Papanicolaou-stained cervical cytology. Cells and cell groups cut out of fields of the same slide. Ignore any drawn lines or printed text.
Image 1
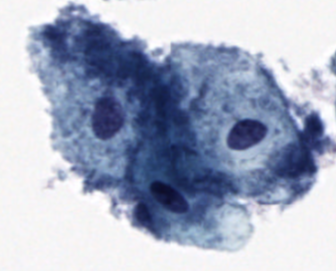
{"finding": "Gardnerella vaginalis", "category": "organism"}
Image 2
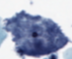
{"finding": "Gardnerella vaginalis", "category": "organism"}
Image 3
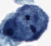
{"finding": "Gardnerella vaginalis", "category": "organism"}
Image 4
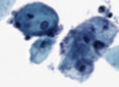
{"finding": "Gardnerella vaginalis", "category": "organism"}
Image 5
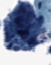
{"finding": "Gardnerella vaginalis", "category": "organism"}
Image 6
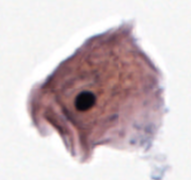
{"finding": "superficial squamous cell(s)", "category": "normal cellular component"}
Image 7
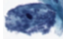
{"finding": "Gardnerella vaginalis", "category": "organism"}
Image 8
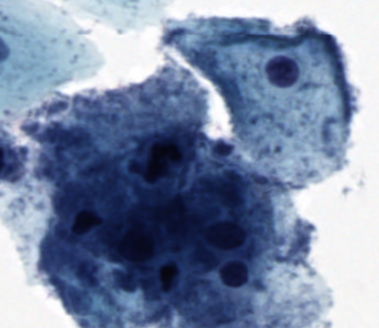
{"finding": "Gardnerella vaginalis", "category": "organism"}